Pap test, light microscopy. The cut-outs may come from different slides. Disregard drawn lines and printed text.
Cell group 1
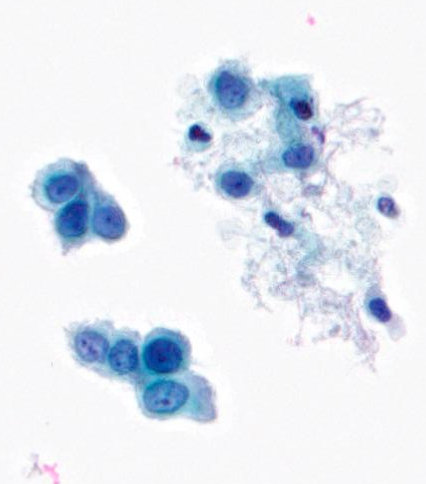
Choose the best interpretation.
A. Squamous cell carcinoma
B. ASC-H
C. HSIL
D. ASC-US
C. HSIL
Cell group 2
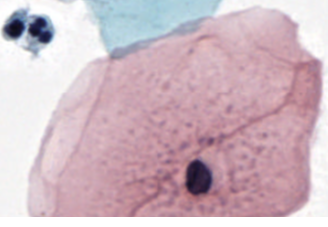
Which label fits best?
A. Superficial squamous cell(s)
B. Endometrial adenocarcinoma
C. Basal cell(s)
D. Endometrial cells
A. Superficial squamous cell(s)
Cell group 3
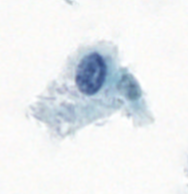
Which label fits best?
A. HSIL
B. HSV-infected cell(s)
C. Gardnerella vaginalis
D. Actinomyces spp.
C. Gardnerella vaginalis